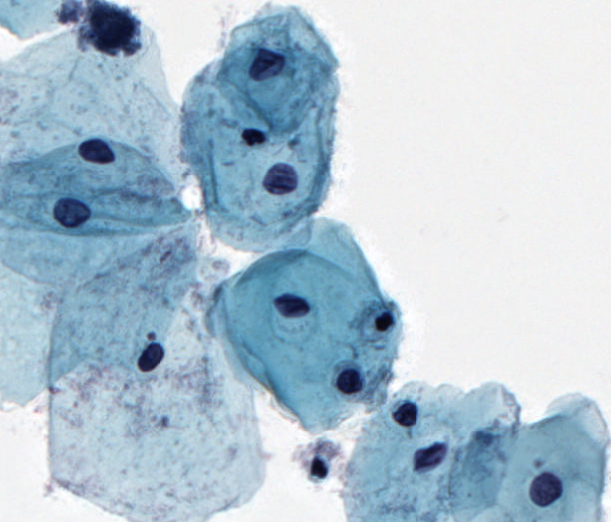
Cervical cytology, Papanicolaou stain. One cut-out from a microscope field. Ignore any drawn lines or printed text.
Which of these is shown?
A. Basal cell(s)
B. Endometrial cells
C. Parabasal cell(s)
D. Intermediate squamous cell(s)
D. Intermediate squamous cell(s)